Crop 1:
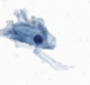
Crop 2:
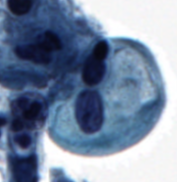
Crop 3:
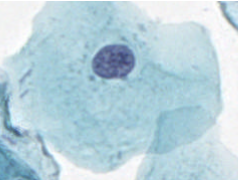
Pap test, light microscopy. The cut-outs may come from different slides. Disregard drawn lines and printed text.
Crop 1: intermediate squamous cell(s)
Crop 2: LSIL
Crop 3: intermediate squamous cell(s)